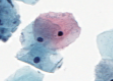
Gynecologic cytology (Pap test).
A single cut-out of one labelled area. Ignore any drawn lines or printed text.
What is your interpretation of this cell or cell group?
Superficial squamous cell(s). Category: normal cellular component.